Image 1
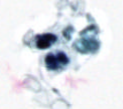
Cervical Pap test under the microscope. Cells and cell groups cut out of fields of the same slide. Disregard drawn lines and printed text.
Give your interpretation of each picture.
Read as polymorphonuclear neutrophil(s).
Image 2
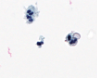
Interpretation: polymorphonuclear neutrophil(s).
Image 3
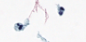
Read as polymorphonuclear neutrophil(s).
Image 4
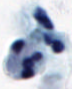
The finding here is polymorphonuclear neutrophil(s).
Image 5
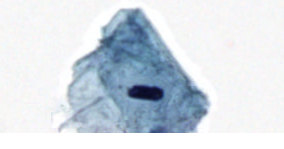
Read as intermediate squamous cell(s).